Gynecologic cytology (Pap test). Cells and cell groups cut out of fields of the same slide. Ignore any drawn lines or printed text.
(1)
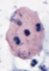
Finding: superficial squamous cell(s)
Category: normal cellular component
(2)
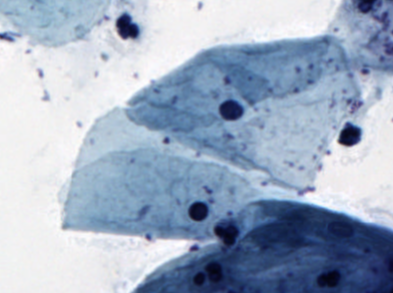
Finding: superficial squamous cell(s)
Category: normal cellular component
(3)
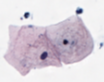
Finding: superficial squamous cell(s)
Category: normal cellular component
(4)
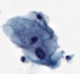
Finding: ASC-US
Category: epithelial cell abnormality, squamous
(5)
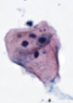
Finding: superficial squamous cell(s)
Category: normal cellular component